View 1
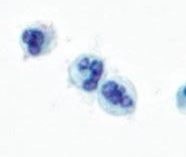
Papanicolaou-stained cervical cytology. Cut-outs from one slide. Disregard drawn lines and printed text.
The finding here is neutrophil(s).
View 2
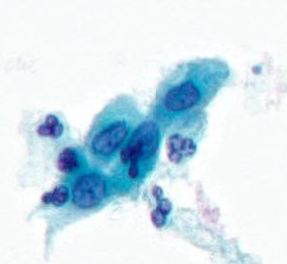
The finding here is squamous metaplasia.
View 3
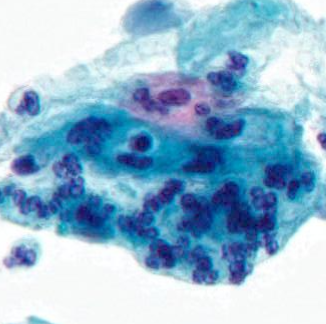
Interpretation: neutrophil(s).
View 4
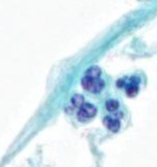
Interpretation: neutrophil(s).
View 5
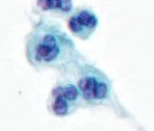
Read as neutrophil(s).